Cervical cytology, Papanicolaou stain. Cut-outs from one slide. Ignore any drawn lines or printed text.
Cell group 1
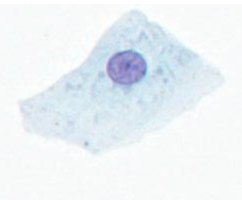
Interpretation: intermediate squamous cell(s).
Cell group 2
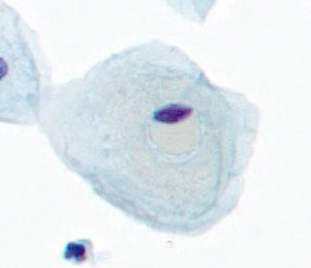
Seen here: superficial squamous cell(s) (category: normal cellular component).
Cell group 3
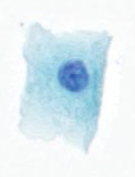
This shows intermediate squamous cell(s).
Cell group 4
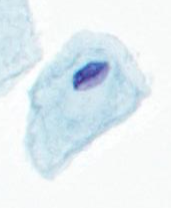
Seen here: intermediate squamous cell(s) (category: normal cellular component).
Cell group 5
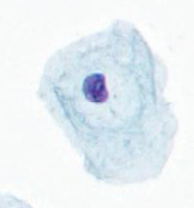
This shows intermediate squamous cell(s).